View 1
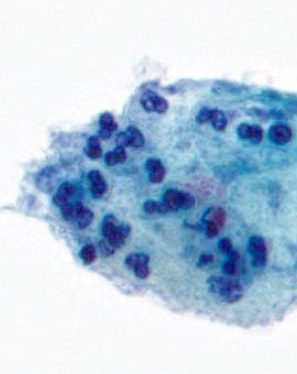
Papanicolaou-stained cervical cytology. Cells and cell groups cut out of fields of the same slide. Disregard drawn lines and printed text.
This shows neutrophil(s).
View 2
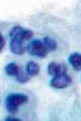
The finding here is neutrophil(s).
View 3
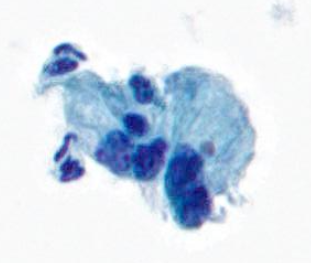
This shows endocervical glandular cell(s).
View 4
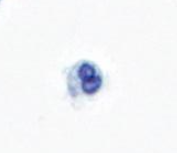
The finding here is neutrophil(s).
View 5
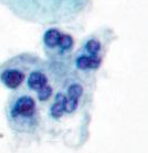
Read as neutrophil(s).
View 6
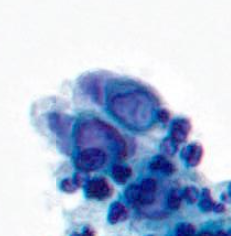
Seen here: cellular changes consistent with herpes simplex virus (category: organism).
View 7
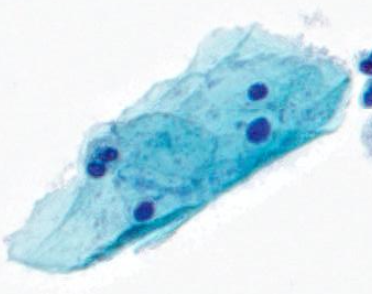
The finding here is superficial squamous cell(s).
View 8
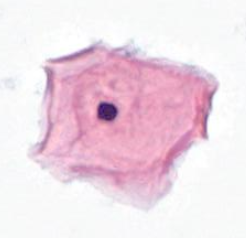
Superficial squamous cell(s).